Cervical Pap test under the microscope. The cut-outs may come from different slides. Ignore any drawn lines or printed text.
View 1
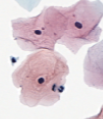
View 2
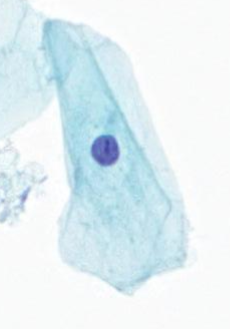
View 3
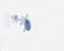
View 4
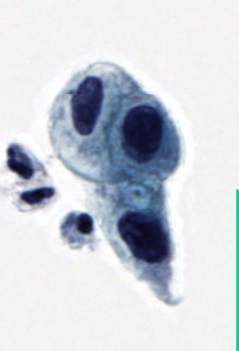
View 1: superficial squamous cell(s)
View 2: intermediate squamous cell(s)
View 3: Trichomonas vaginalis
View 4: ASC-H